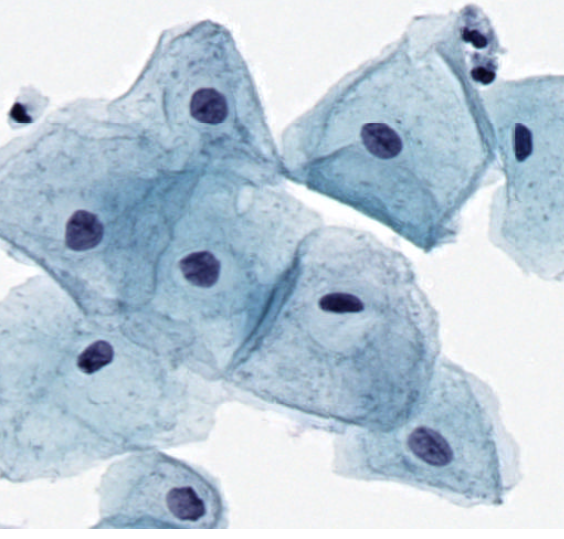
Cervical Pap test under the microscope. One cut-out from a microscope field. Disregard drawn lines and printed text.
Intermediate squamous cell(s). Category: normal cellular component.